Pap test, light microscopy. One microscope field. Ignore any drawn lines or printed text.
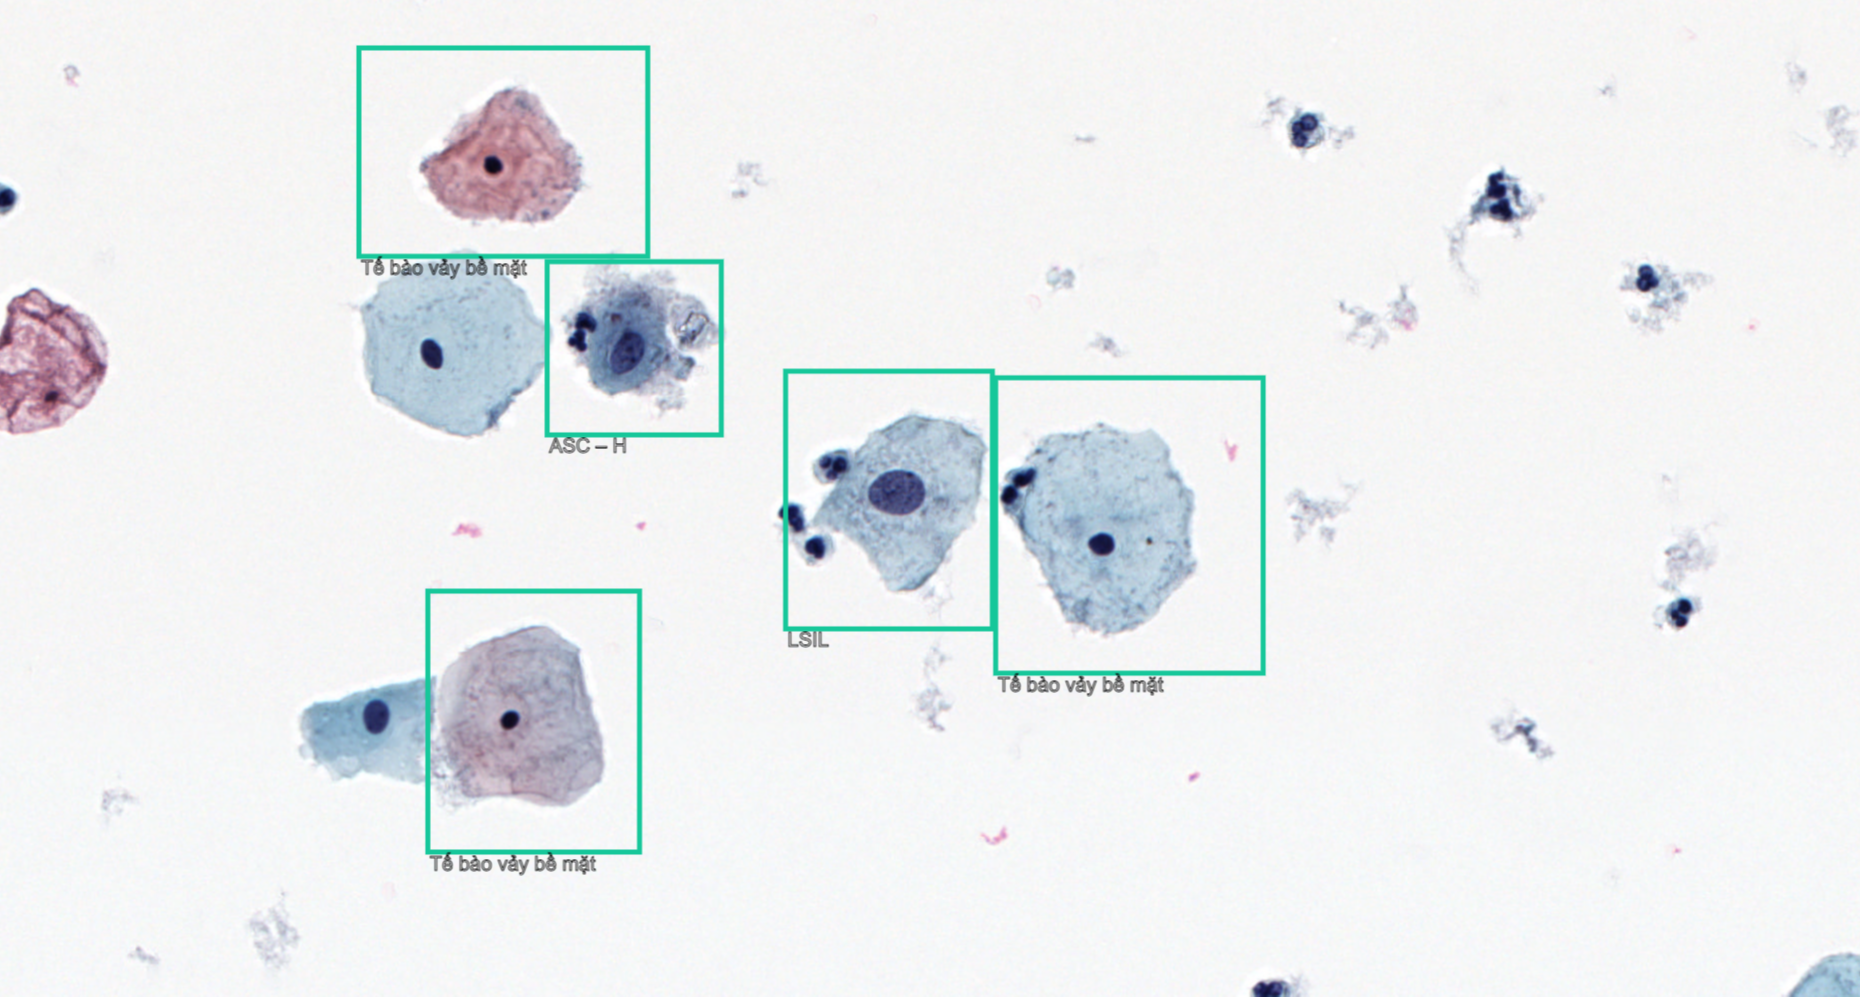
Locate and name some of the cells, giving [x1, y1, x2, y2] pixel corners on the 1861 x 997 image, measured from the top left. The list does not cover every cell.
- [324, 231, 565, 449]: superficial squamous cell(s)
- [359, 48, 648, 257]: superficial squamous cell(s)
- [385, 84, 606, 233]: superficial squamous cell(s)
- [428, 592, 640, 853]: superficial squamous cell(s)
- [996, 378, 1264, 674]: superficial squamous cell(s)